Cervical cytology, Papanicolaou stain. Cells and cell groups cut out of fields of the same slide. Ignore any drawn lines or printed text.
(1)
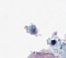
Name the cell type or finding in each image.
The finding here is Trichomonas vaginalis.
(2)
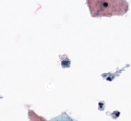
This shows Trichomonas vaginalis.
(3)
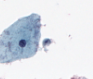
Seen here: Trichomonas vaginalis (category: organism).
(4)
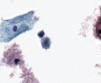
This shows Trichomonas vaginalis.
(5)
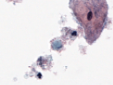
The finding here is Trichomonas vaginalis.
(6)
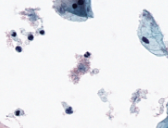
Seen here: Trichomonas vaginalis (category: organism).
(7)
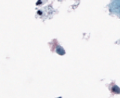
Trichomonas vaginalis. Category: organism.
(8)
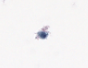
Interpretation: Trichomonas vaginalis.